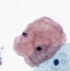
Gynecologic cytology (Pap test).
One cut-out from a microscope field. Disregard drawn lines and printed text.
The finding here is superficial squamous cell(s).